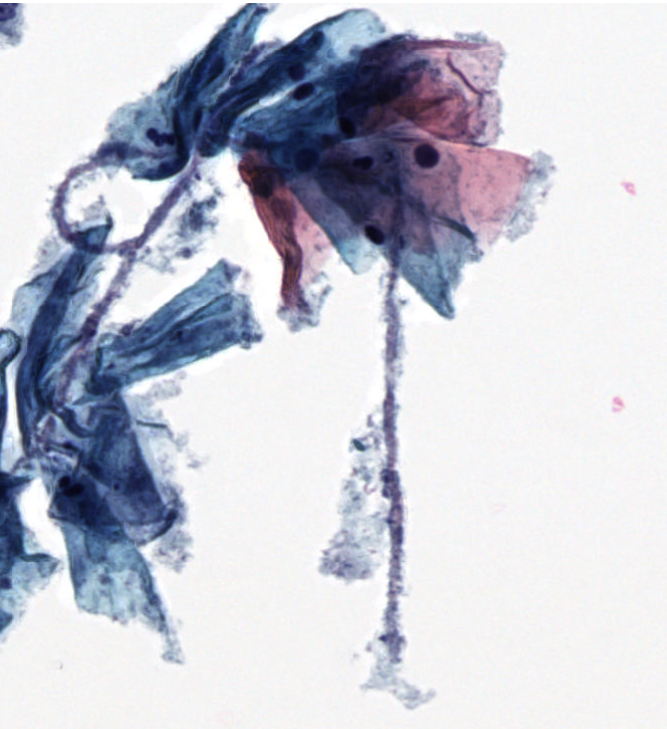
Cervical Pap test under the microscope.
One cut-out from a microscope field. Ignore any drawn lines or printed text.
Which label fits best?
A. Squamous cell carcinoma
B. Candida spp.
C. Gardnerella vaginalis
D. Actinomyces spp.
B. Candida spp.